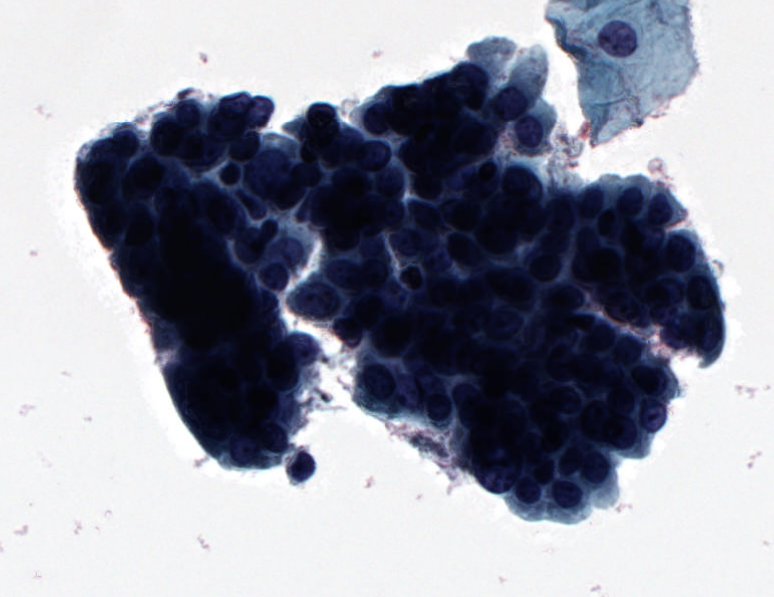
Cervical Pap test under the microscope.
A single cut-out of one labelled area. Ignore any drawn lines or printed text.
The finding here is atypical endocervical cells, not otherwise specified.